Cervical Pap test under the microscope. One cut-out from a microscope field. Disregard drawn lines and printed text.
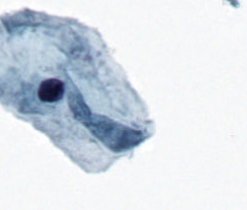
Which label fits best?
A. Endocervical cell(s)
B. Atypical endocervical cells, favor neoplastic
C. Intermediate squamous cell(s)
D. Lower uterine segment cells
C. Intermediate squamous cell(s)